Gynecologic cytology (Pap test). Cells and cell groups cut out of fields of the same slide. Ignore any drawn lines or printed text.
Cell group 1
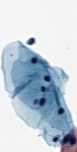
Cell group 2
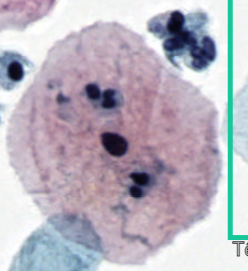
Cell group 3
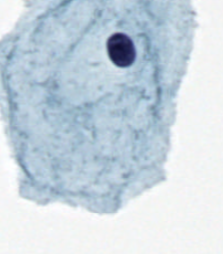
Cell group 1: intermediate squamous cell(s)
Cell group 2: superficial squamous cell(s)
Cell group 3: intermediate squamous cell(s)